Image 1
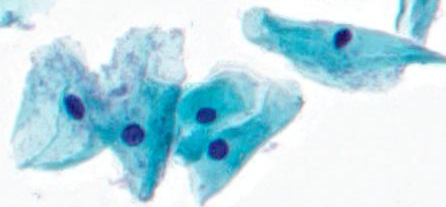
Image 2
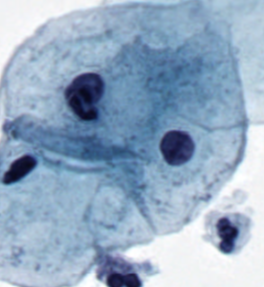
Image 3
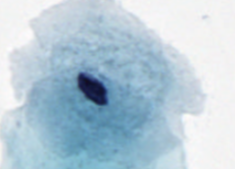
Gynecologic cytology (Pap test).
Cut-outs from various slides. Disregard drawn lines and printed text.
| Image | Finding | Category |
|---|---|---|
| 1 | intermediate squamous cell(s) | normal cellular component |
| 2 | intermediate squamous cell(s) | normal cellular component |
| 3 | superficial squamous cell(s) | normal cellular component |